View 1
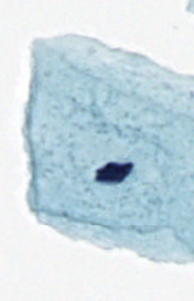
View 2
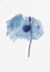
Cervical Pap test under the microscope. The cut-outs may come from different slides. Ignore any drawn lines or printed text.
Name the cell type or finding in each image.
View 1: intermediate squamous cell(s)
View 2: fungal organisms morphologically consistent with Candida spp.